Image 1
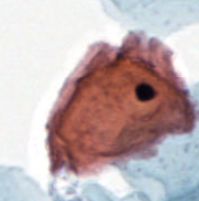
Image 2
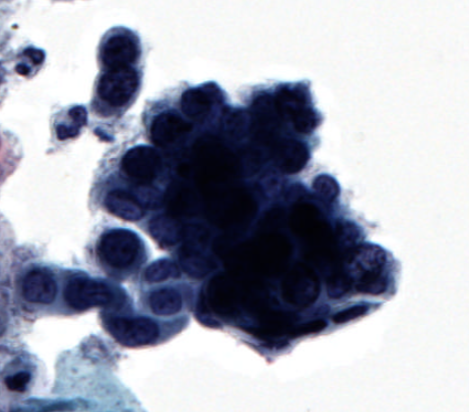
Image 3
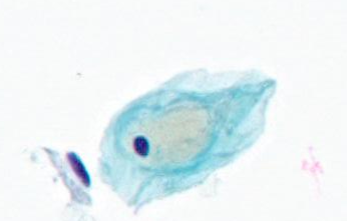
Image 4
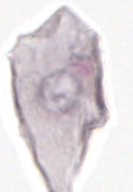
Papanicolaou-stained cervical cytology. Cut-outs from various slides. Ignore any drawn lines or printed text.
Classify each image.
Image 1: superficial squamous cell(s)
Image 2: HSIL
Image 3: superficial squamous cell(s)
Image 4: superficial squamous cell(s)